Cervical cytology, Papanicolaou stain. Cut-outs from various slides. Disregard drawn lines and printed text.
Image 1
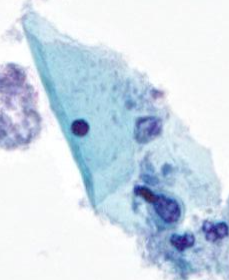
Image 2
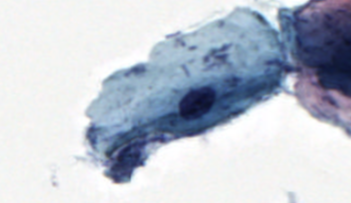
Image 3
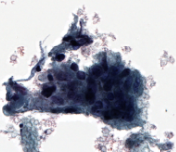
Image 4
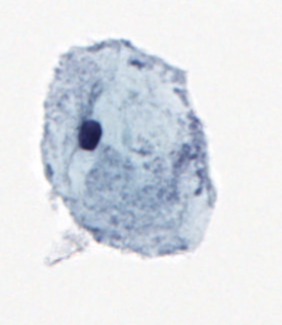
Image 1: superficial squamous cell(s)
Image 2: intermediate squamous cell(s)
Image 3: high-grade squamous intraepithelial lesion (HSIL)
Image 4: intermediate squamous cell(s)